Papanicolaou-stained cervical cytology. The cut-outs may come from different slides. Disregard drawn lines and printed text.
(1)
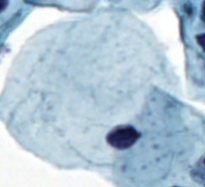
{"finding": "superficial squamous cell(s)", "category": "normal cellular component"}
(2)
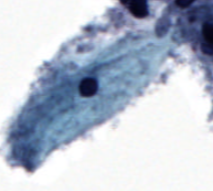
{"finding": "intermediate squamous cell(s)", "category": "normal cellular component"}
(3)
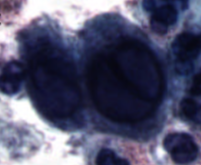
{"finding": "HSV-infected cell(s)", "category": "organism"}
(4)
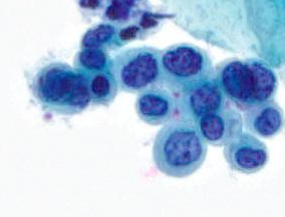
{"finding": "HSIL", "category": "epithelial cell abnormality, squamous"}